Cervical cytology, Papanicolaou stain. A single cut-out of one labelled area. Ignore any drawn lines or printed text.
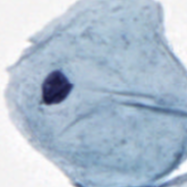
Interpretation: superficial squamous cell(s).